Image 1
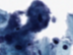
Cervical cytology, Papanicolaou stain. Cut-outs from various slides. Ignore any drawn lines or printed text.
{"finding": "Gardnerella vaginalis", "category": "organism"}
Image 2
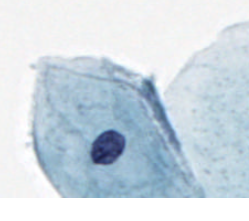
{"finding": "intermediate squamous cell(s)", "category": "normal cellular component"}
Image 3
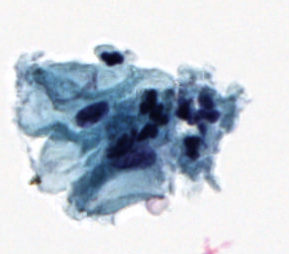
{"finding": "intermediate squamous cell(s)", "category": "normal cellular component"}